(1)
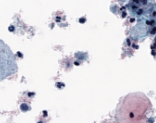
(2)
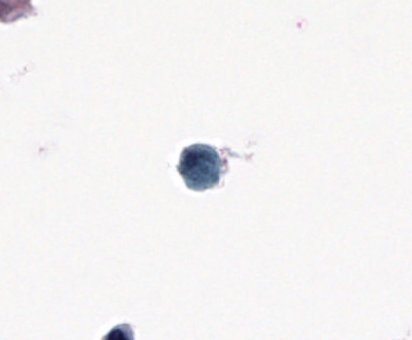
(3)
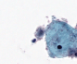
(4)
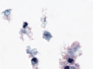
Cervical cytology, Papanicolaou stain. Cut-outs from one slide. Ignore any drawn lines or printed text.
Image 1: Trichomonas vaginalis
Image 2: Trichomonas vaginalis
Image 3: Trichomonas vaginalis
Image 4: Trichomonas vaginalis